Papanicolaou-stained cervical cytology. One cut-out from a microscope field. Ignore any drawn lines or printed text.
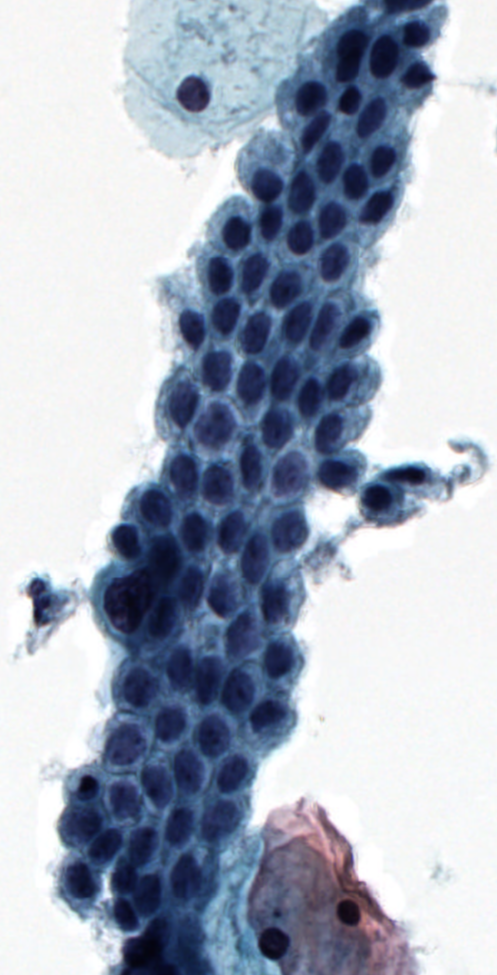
Finding: endocervical glandular cell(s)
Category: normal cellular component